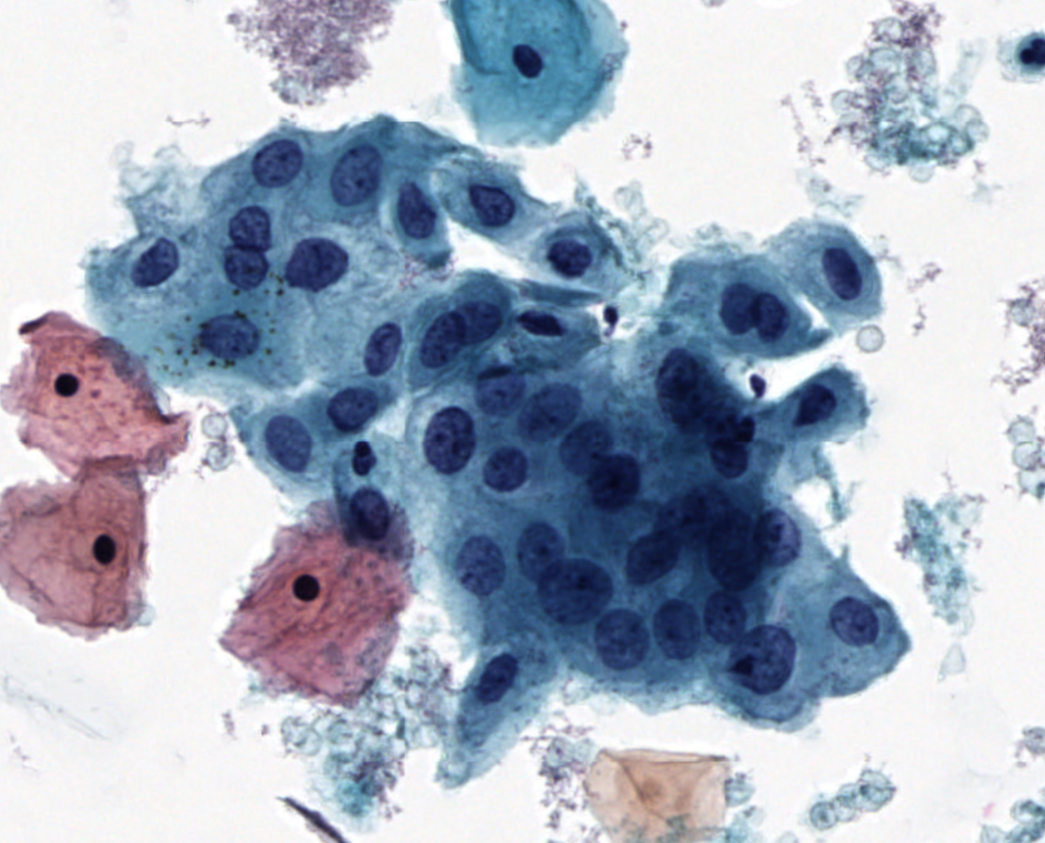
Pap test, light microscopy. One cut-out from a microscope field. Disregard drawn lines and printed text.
Interpretation: squamous metaplasia.